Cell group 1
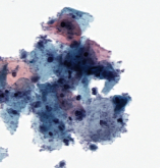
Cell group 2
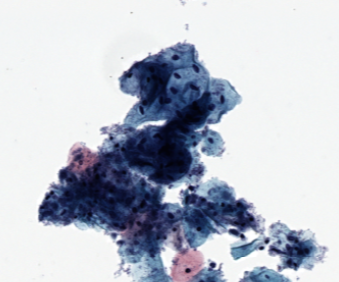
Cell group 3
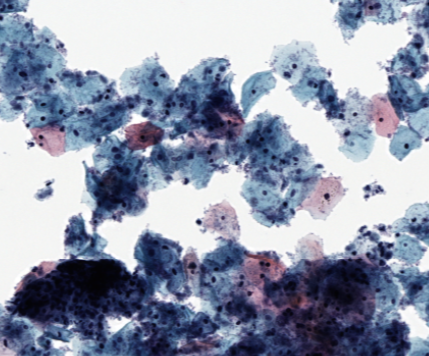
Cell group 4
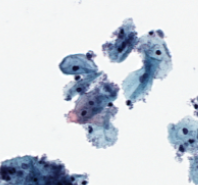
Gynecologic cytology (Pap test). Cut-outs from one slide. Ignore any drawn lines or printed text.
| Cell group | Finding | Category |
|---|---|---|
| 1 | shift in flora suggestive of bacterial vaginosis | organism |
| 2 | shift in flora suggestive of bacterial vaginosis | organism |
| 3 | shift in flora suggestive of bacterial vaginosis | organism |
| 4 | shift in flora suggestive of bacterial vaginosis | organism |